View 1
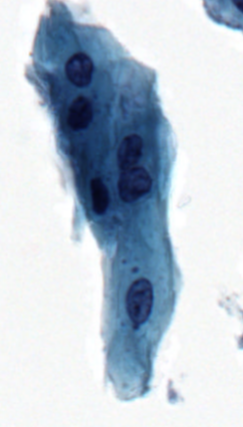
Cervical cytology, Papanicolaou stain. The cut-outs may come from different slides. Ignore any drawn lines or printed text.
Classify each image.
Intermediate squamous cell(s).
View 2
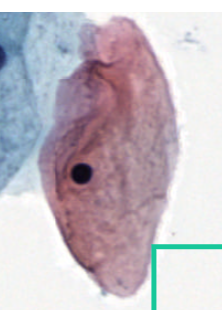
Interpretation: superficial squamous cell(s).
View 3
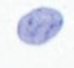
Read as lymphocyte(s).